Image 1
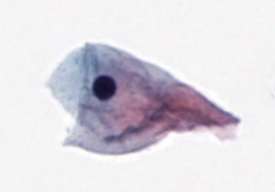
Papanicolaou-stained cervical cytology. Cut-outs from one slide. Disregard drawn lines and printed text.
Finding: superficial squamous cell(s)
Category: normal cellular component
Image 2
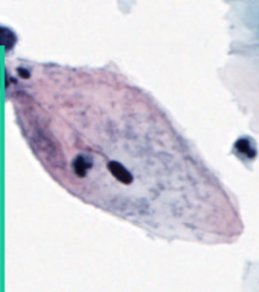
Finding: superficial squamous cell(s)
Category: normal cellular component
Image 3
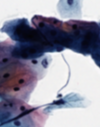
Finding: Candida spp.
Category: organism
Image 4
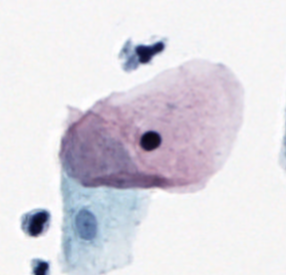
Finding: superficial squamous cell(s)
Category: normal cellular component
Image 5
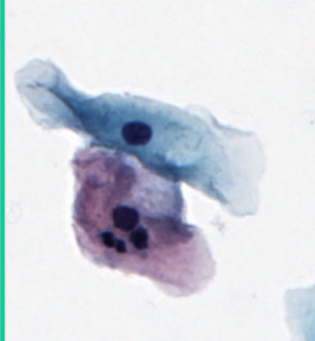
Finding: superficial squamous cell(s)
Category: normal cellular component
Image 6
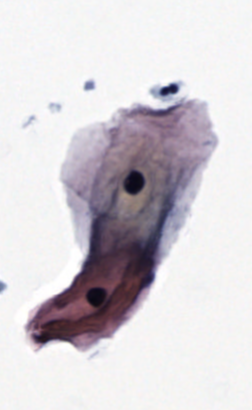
Finding: superficial squamous cell(s)
Category: normal cellular component